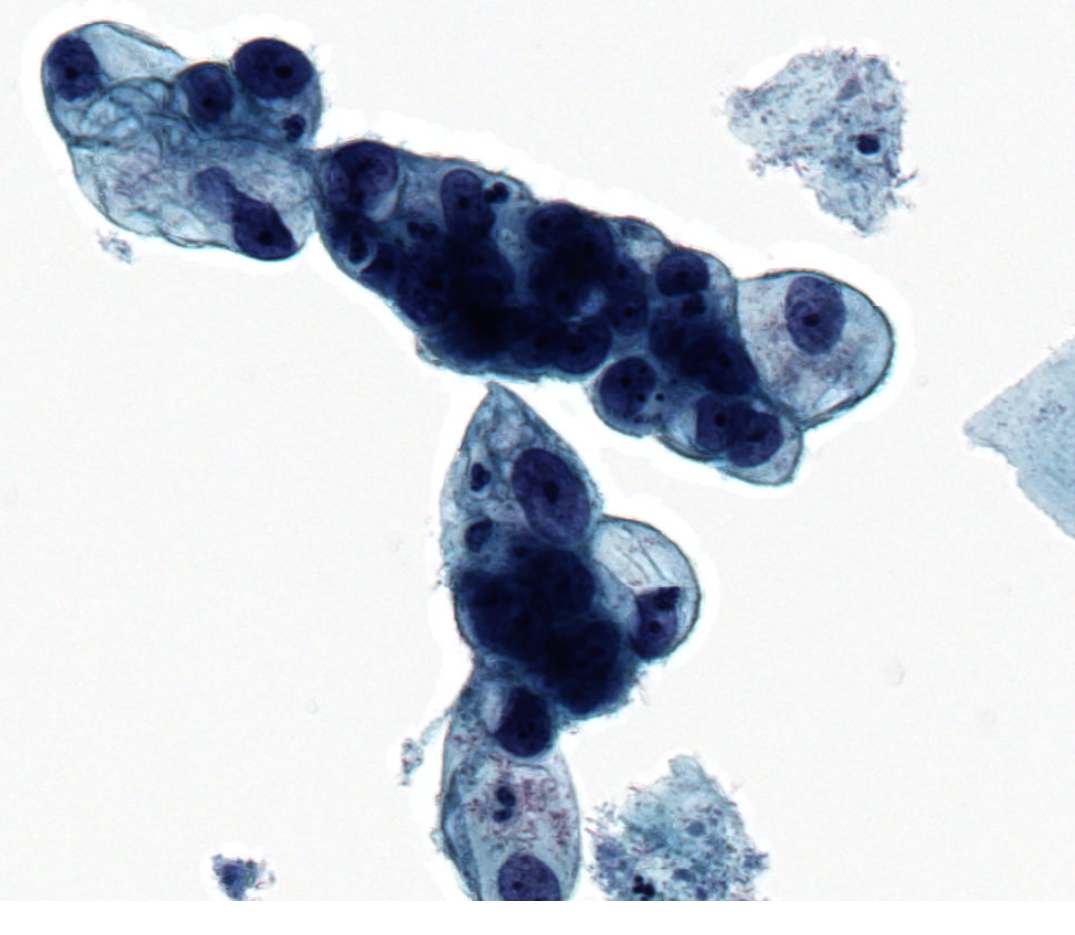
Papanicolaou-stained cervical cytology.
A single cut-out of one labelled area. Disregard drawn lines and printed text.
Finding: endometrial cells